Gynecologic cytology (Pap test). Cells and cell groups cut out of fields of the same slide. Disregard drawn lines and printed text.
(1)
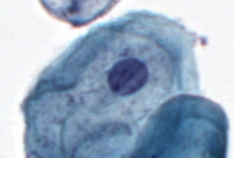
Read as intermediate squamous cell(s).
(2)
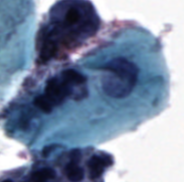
Read as atypical squamous cells of undetermined significance (ASC-US).
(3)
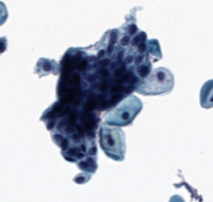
Endocervical cell(s).
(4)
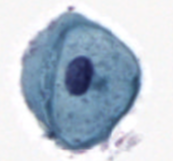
Atypical squamous cells of undetermined significance (ASC-US).
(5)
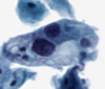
The finding here is LSIL.